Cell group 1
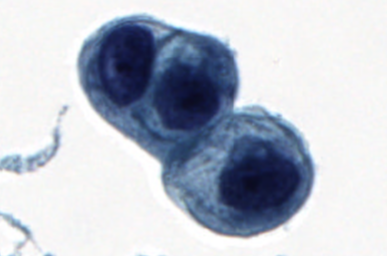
Papanicolaou-stained cervical cytology.
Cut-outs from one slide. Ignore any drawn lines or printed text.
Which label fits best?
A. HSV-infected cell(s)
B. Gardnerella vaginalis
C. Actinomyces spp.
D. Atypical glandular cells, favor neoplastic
D. Atypical glandular cells, favor neoplastic
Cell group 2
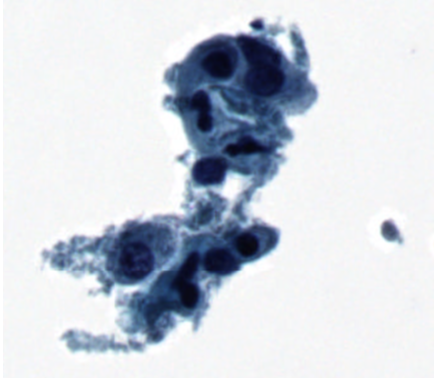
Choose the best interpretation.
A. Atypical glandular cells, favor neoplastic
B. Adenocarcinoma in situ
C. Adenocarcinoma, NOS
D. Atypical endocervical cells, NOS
B. Adenocarcinoma in situ